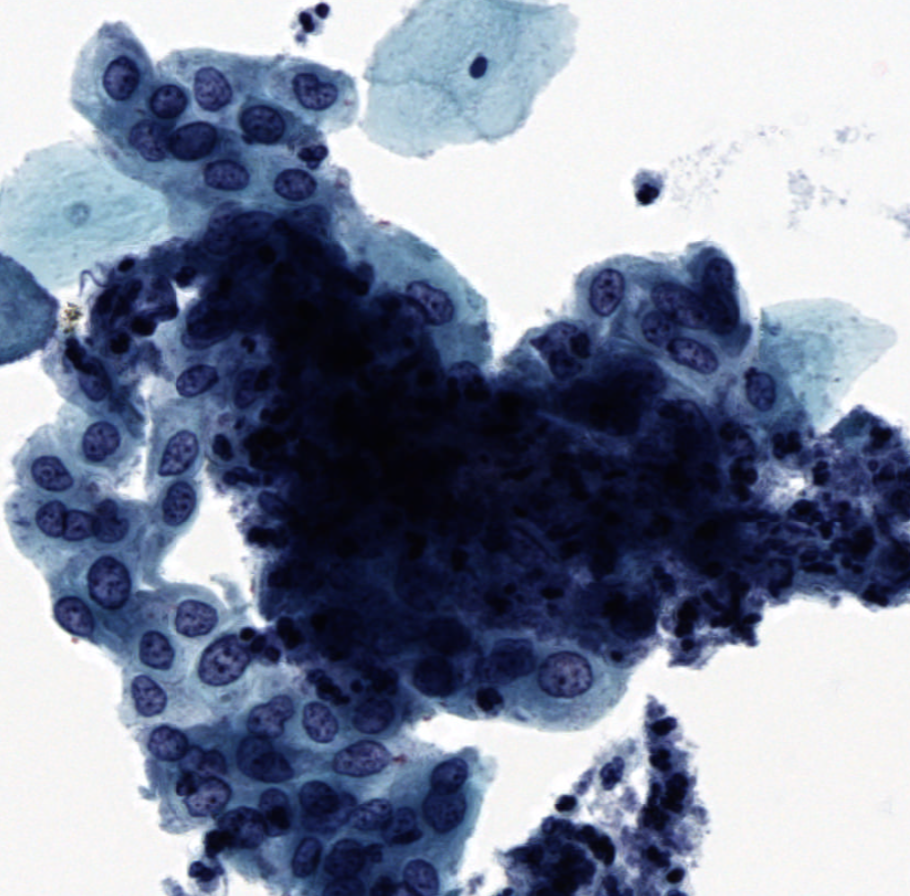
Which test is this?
Papanicolaou-stained cervical cytology.
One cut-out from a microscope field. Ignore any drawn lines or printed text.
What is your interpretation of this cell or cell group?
Squamous cell(s) with repair.